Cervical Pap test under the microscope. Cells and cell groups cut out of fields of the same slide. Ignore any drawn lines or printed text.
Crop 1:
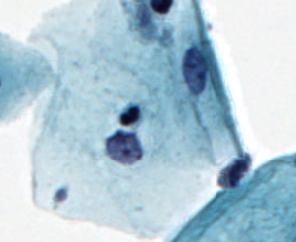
Intermediate squamous cell(s).
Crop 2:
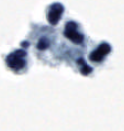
Neutrophil(s).
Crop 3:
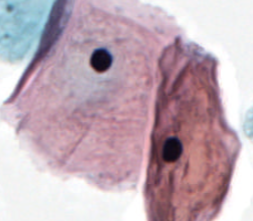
Seen here: superficial squamous cell(s) (category: normal cellular component).
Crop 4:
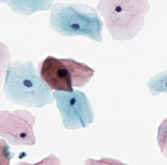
Seen here: keratotic change (category: non-neoplastic finding).
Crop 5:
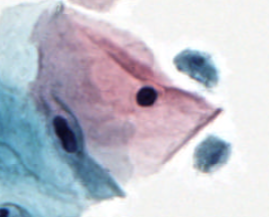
Interpretation: superficial squamous cell(s).
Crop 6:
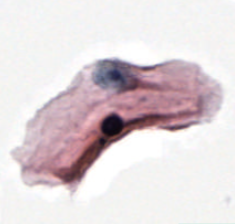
Superficial squamous cell(s).